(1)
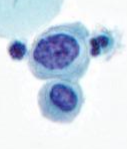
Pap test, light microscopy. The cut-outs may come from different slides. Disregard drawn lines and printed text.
The finding here is HSIL.
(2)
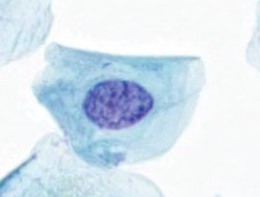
The finding here is low-grade squamous intraepithelial lesion (LSIL).
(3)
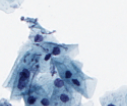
This shows Candida spp.